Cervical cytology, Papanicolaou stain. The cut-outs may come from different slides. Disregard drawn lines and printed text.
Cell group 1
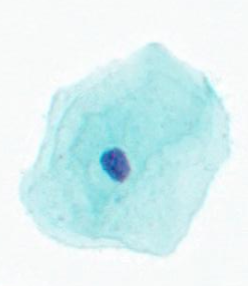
This shows intermediate squamous cell(s).
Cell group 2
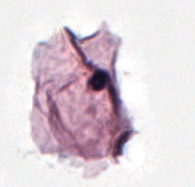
Superficial squamous cell(s). Category: normal cellular component.
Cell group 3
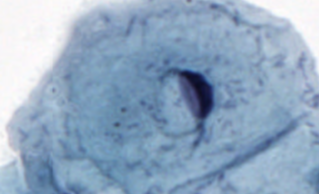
Interpretation: superficial squamous cell(s).
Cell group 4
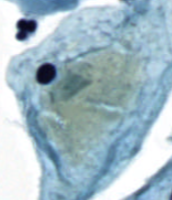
This shows superficial squamous cell(s).
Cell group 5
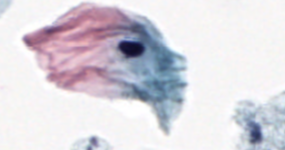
Interpretation: superficial squamous cell(s).